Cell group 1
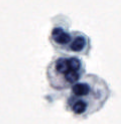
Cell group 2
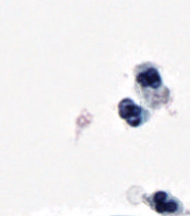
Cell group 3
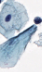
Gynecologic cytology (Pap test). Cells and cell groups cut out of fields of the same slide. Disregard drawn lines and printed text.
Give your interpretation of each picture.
Cell group 1: polymorphonuclear neutrophil(s)
Cell group 2: polymorphonuclear neutrophil(s)
Cell group 3: intermediate squamous cell(s)